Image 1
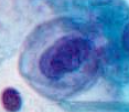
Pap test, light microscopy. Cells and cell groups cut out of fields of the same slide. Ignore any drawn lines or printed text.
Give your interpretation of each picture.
Interpretation: ASC-H.
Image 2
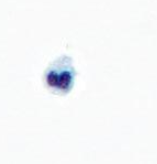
Read as polymorphonuclear neutrophil(s).
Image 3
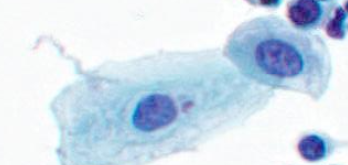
This shows squamous metaplasia.
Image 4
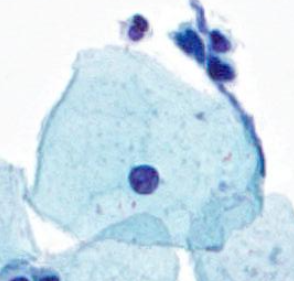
Seen here: superficial squamous cell(s) (category: normal cellular component).
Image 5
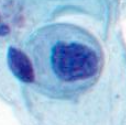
Seen here: ASC-H (category: epithelial cell abnormality, squamous).
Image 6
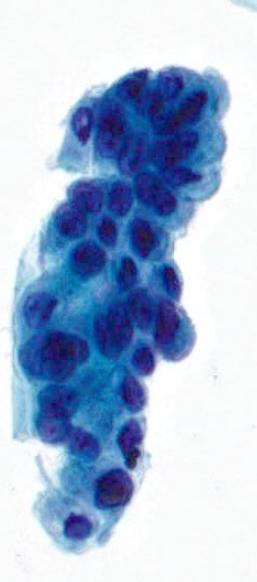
The finding here is endocervical glandular cell(s).